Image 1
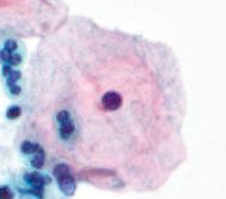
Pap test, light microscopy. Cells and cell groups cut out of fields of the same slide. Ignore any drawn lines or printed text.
Finding: superficial squamous cell(s)
Category: normal cellular component
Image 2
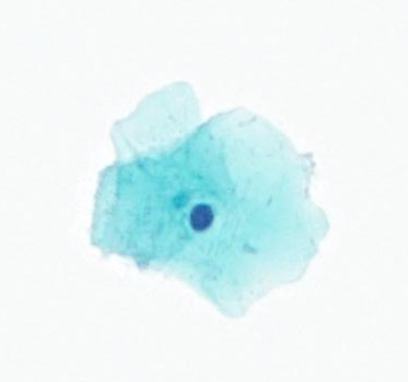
Finding: intermediate squamous cell(s)
Category: normal cellular component
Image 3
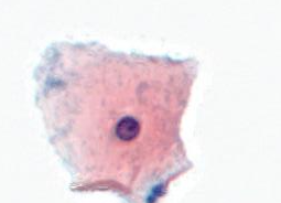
Finding: Gardnerella vaginalis
Category: organism
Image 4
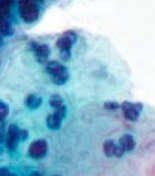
Finding: polymorphonuclear neutrophil(s)
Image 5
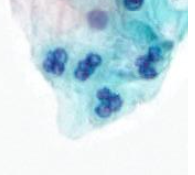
Finding: polymorphonuclear neutrophil(s)
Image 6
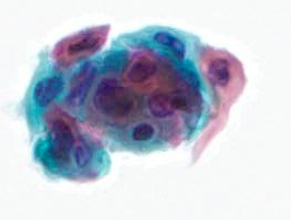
Finding: low-grade squamous intraepithelial lesion (LSIL)
Category: epithelial cell abnormality, squamous
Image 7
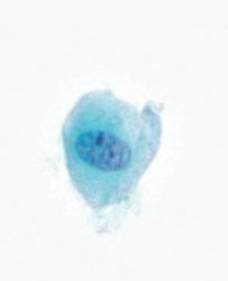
Finding: squamous metaplasia
Category: non-neoplastic finding
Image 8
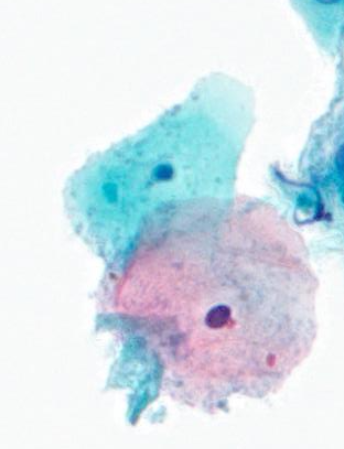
Finding: superficial squamous cell(s)
Category: normal cellular component